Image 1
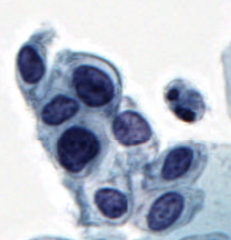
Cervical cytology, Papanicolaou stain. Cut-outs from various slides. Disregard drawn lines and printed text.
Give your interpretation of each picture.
This shows high-grade squamous intraepithelial lesion (HSIL).
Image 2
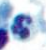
Interpretation: neutrophil(s).
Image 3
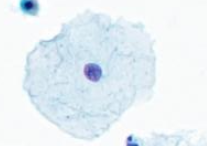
Seen here: superficial squamous cell(s) (category: normal cellular component).
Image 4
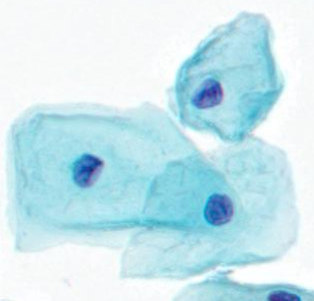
Read as intermediate squamous cell(s).